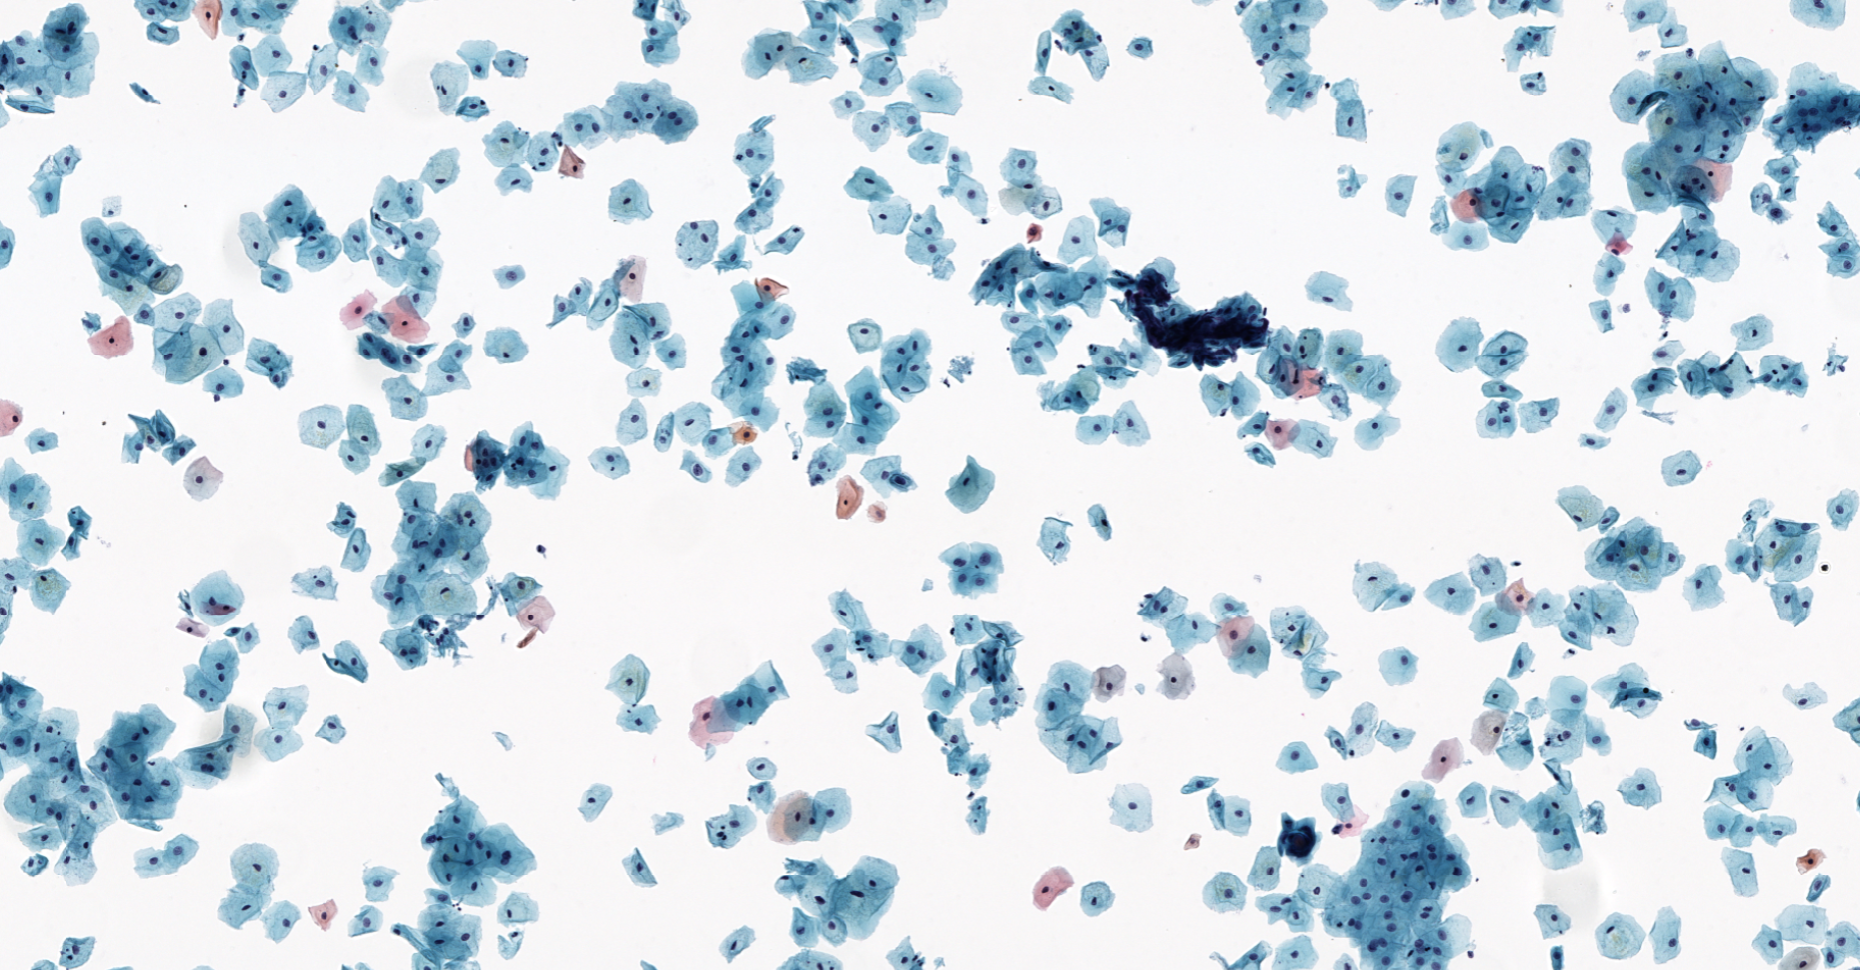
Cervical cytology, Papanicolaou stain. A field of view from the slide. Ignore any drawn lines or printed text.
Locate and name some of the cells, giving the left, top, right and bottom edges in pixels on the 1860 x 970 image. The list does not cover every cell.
1. ASC-US: left=667, top=449, right=728, bottom=496
2. ASC-US: left=865, top=442, right=940, bottom=510